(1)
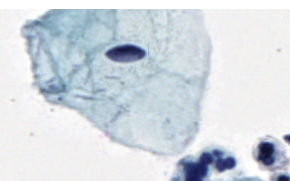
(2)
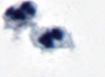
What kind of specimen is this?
Papanicolaou-stained cervical cytology.
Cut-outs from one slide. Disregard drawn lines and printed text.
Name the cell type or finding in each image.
Image 1: intermediate squamous cell(s)
Image 2: neutrophil(s)